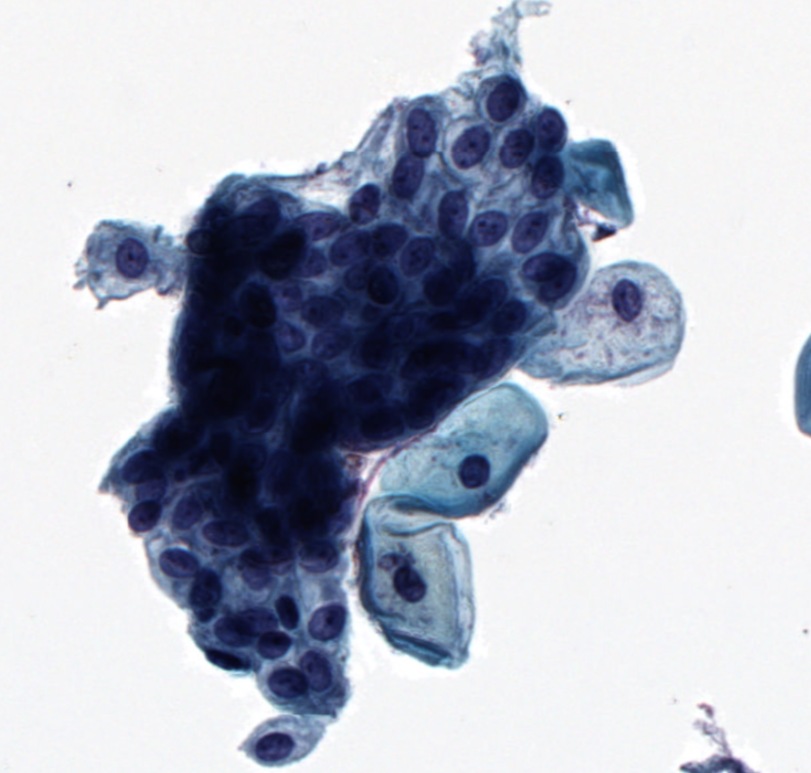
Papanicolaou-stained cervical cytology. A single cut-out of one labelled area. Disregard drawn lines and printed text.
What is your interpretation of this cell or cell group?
This shows endocervical cell(s).